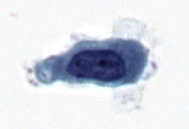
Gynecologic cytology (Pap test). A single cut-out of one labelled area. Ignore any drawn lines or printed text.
Seen here: HSIL (category: epithelial cell abnormality, squamous).